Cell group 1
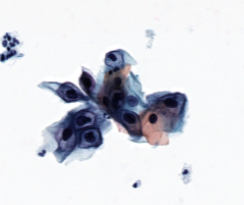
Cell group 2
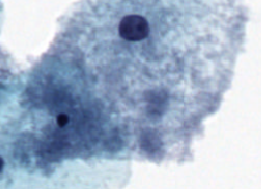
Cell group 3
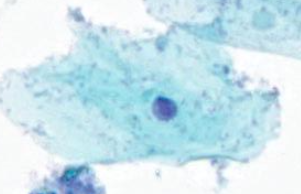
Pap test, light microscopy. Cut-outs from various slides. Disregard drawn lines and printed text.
{"cell_group_1": "LSIL", "cell_group_2": "Gardnerella vaginalis", "cell_group_3": "superficial squamous cell(s)"}